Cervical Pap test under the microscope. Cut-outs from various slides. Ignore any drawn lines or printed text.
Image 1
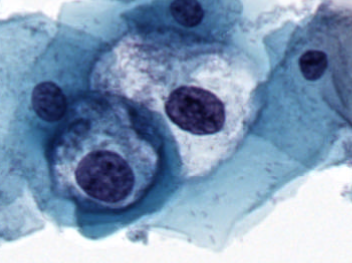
This shows low-grade squamous intraepithelial lesion (LSIL).
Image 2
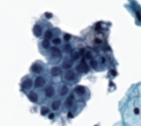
Seen here: endocervical glandular cell(s) (category: normal cellular component).
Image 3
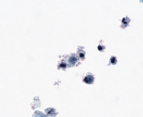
Trichomonas vaginalis.
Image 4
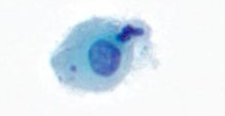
The finding here is squamous metaplasia.